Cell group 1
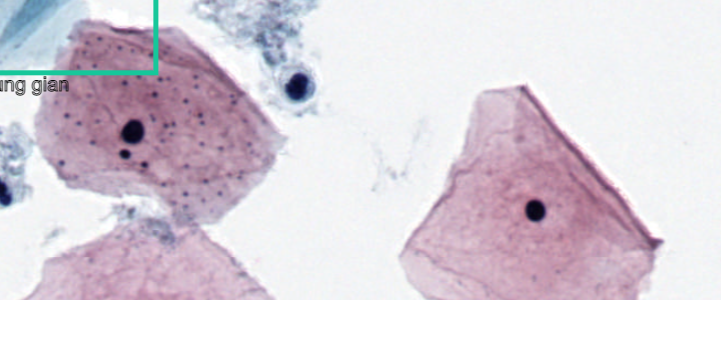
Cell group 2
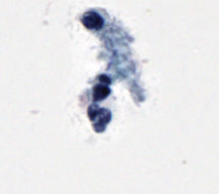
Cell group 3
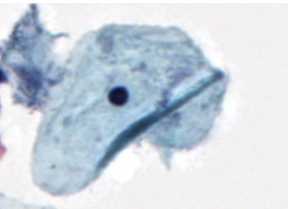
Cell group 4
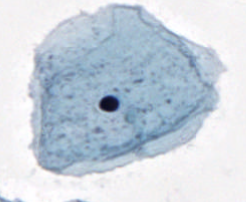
Papanicolaou-stained cervical cytology.
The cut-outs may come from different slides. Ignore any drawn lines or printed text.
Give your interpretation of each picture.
Cell group 1: superficial squamous cell(s)
Cell group 2: neutrophil(s)
Cell group 3: superficial squamous cell(s)
Cell group 4: superficial squamous cell(s)